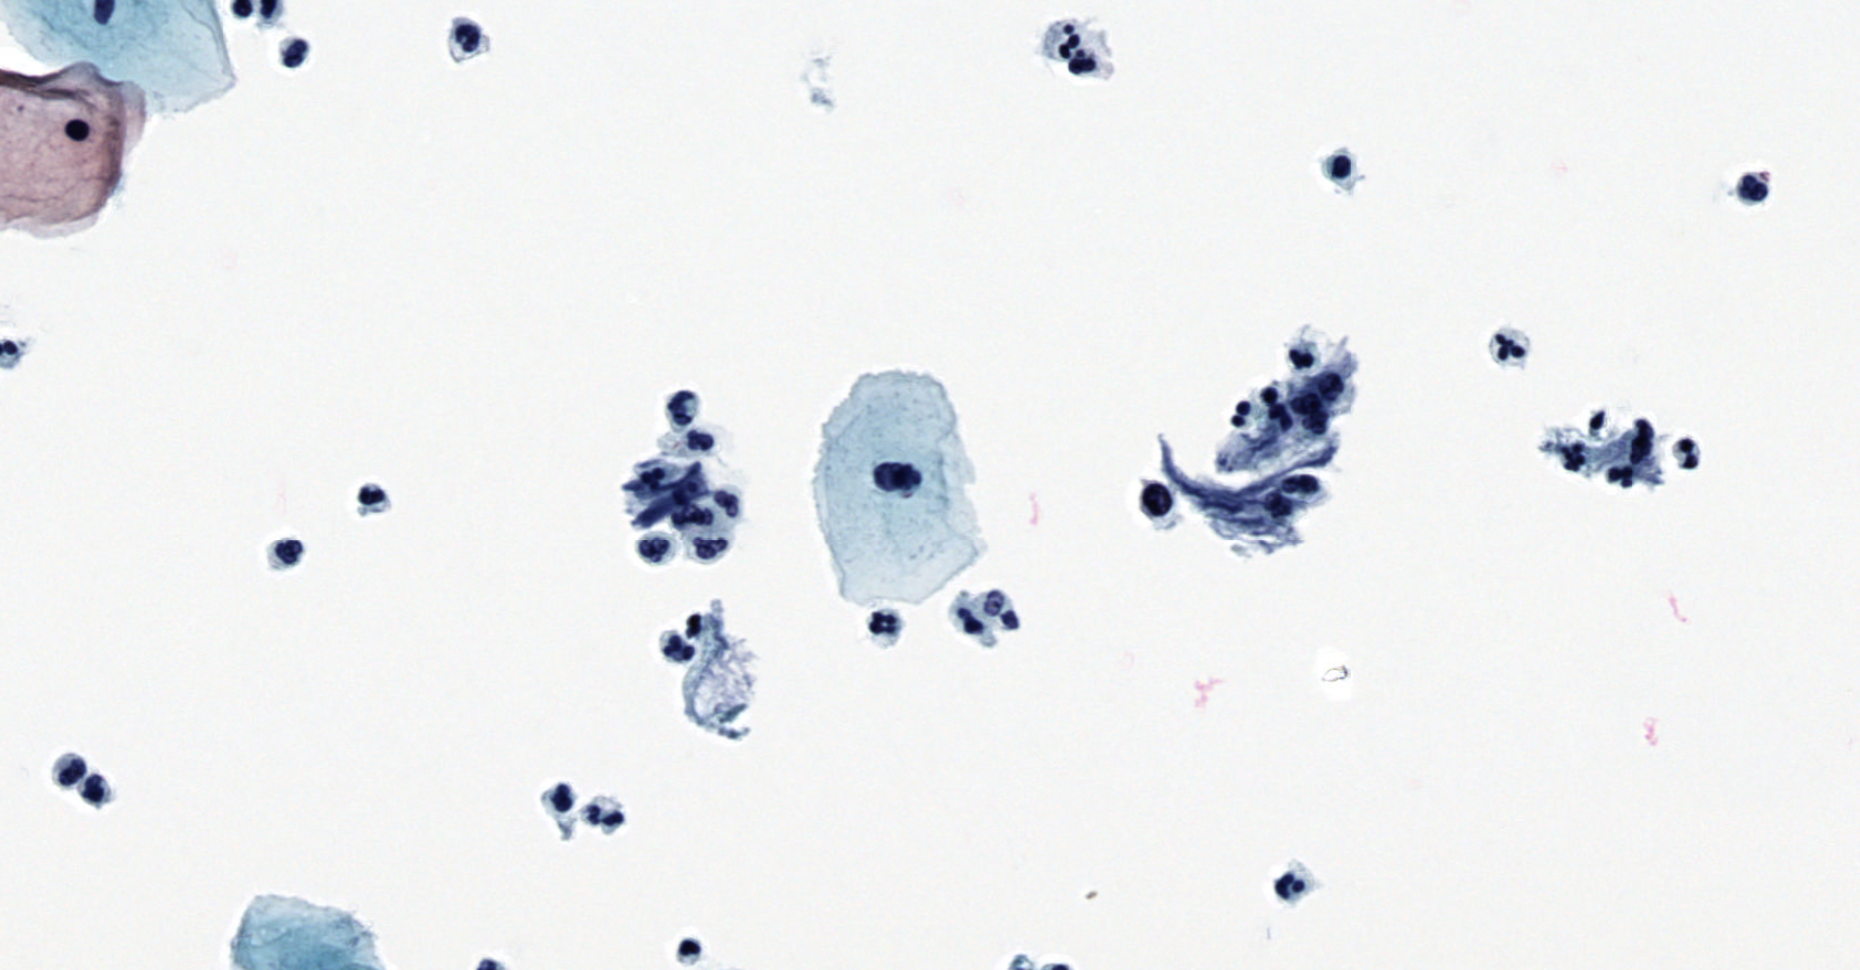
Cervical cytology, Papanicolaou stain.
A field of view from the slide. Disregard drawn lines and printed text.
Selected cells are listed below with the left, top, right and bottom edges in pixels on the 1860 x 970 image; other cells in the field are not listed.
1. Superficial squamous cell(s): left=0, top=0, right=282, bottom=302
2. Intermediate squamous cell(s): left=719, top=324, right=1053, bottom=654